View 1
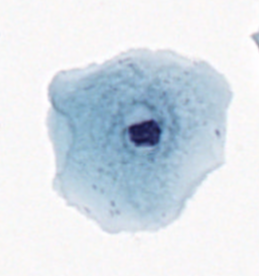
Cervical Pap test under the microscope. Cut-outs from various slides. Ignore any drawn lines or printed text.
Read as superficial squamous cell(s).
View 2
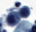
Read as ASC-H.